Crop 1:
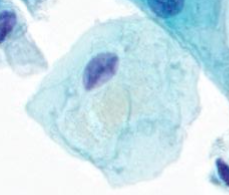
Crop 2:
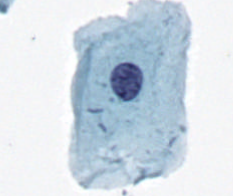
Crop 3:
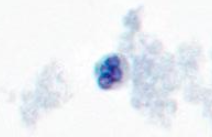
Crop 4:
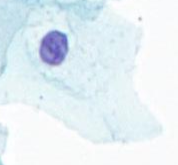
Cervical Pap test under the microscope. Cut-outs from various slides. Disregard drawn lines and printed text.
Crop 1: intermediate squamous cell(s)
Crop 2: intermediate squamous cell(s)
Crop 3: neutrophil(s)
Crop 4: intermediate squamous cell(s)